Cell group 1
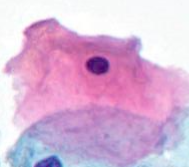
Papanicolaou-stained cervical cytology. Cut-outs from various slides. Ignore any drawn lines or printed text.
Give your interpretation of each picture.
Superficial squamous cell(s).
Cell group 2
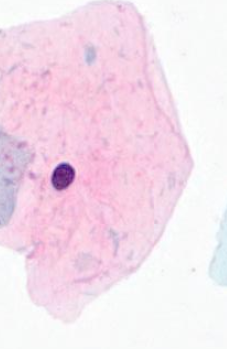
Seen here: superficial squamous cell(s) (category: normal cellular component).
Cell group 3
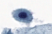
Read as parabasal cell(s).
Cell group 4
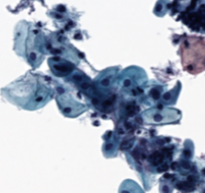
This shows squamous metaplasia.
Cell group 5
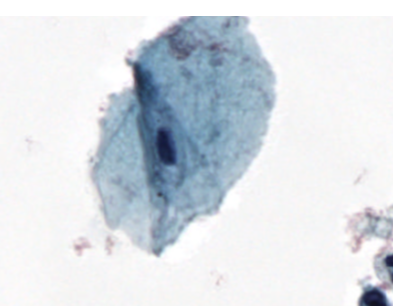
Interpretation: intermediate squamous cell(s).